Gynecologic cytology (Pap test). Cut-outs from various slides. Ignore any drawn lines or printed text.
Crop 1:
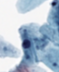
The finding here is ASC-US.
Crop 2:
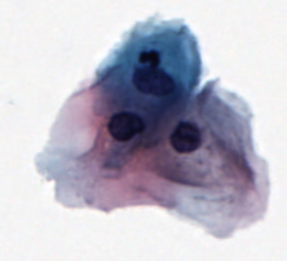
This shows intermediate squamous cell(s).
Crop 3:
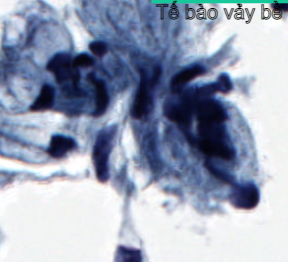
Endocervical glandular cell(s).